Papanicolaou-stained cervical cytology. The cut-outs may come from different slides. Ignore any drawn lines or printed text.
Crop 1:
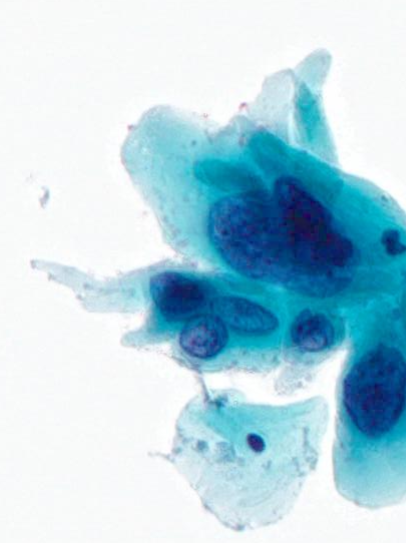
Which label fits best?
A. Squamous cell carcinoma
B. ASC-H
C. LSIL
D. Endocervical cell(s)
C. LSIL
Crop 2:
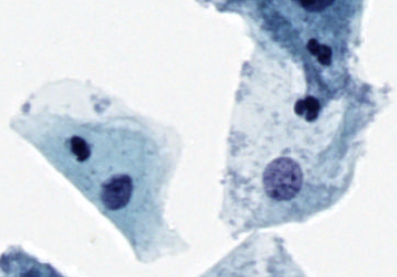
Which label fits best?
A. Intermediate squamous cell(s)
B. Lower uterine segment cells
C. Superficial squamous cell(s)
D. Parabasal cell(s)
A. Intermediate squamous cell(s)
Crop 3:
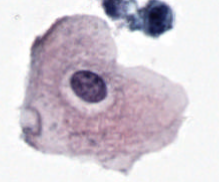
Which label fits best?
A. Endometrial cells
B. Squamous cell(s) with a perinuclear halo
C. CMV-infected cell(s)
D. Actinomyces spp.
B. Squamous cell(s) with a perinuclear halo